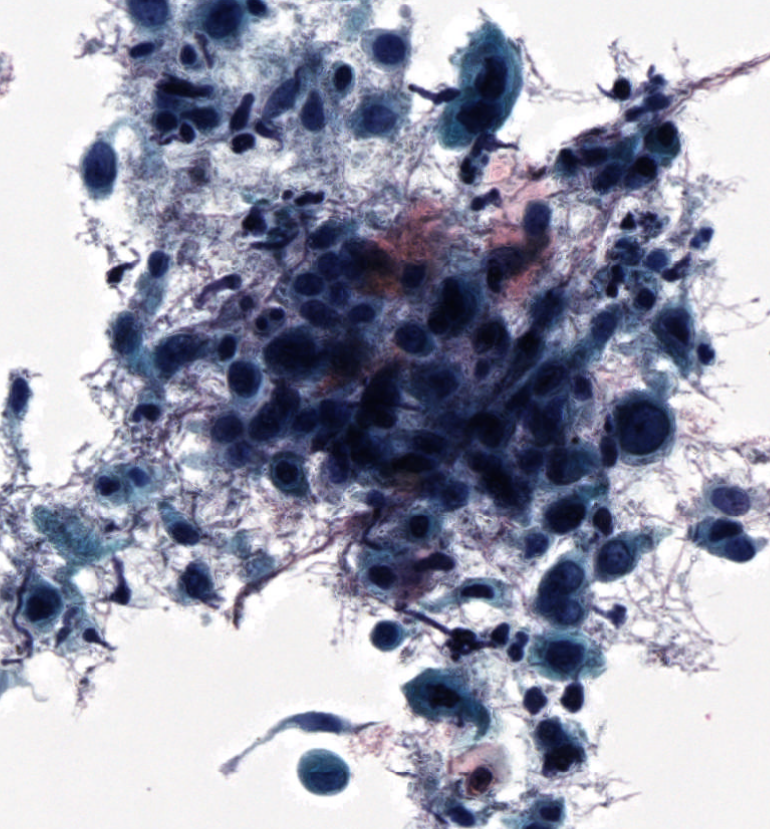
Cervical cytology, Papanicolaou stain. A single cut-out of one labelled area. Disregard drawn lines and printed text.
Read as squamous cell carcinoma.